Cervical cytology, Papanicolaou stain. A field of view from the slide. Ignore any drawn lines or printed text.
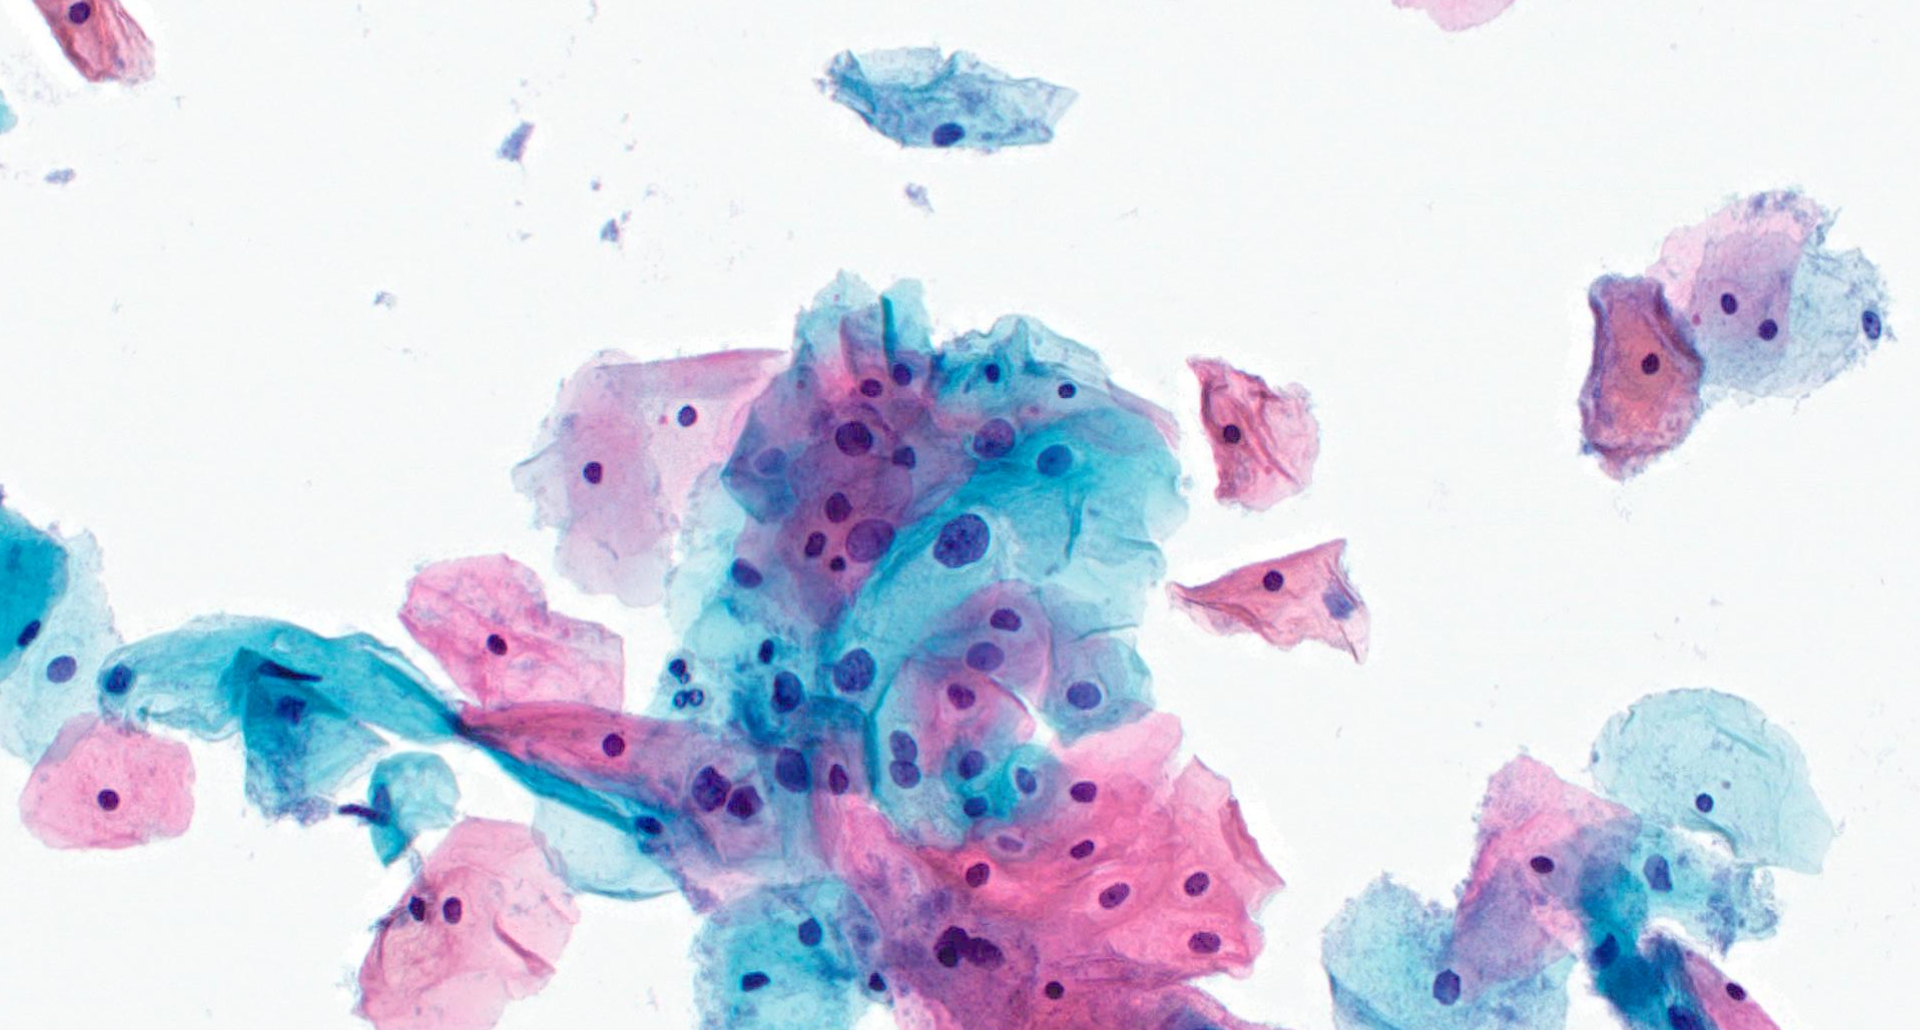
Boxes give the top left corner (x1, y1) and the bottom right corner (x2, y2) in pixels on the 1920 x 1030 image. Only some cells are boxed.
- x1=5, y1=697, x2=216, y2=864: superficial squamous cell(s)
- x1=679, y1=266, x2=1207, y2=870: atypical squamous cells of undetermined significance (ASC-US)
- x1=1539, y1=144, x2=1911, y2=482: superficial squamous cell(s)